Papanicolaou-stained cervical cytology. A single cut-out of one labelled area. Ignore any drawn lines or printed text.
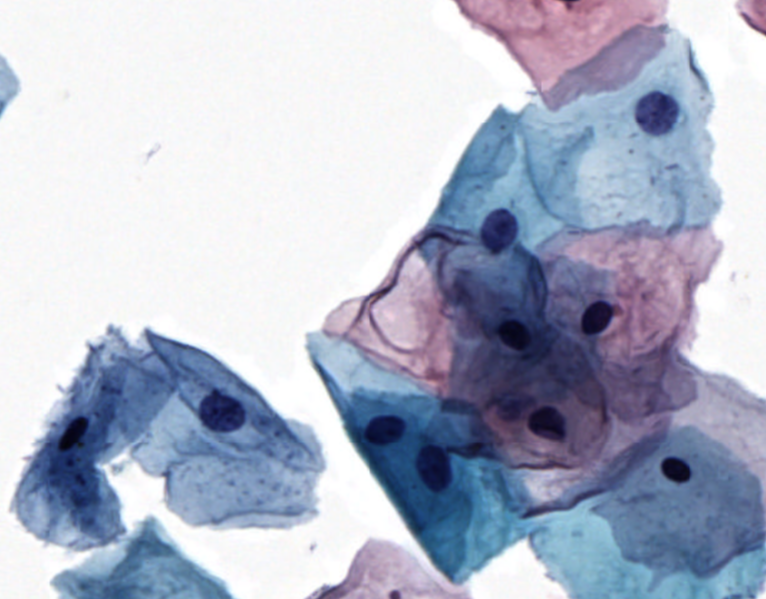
{"finding": "intermediate squamous cell(s)", "category": "normal cellular component"}